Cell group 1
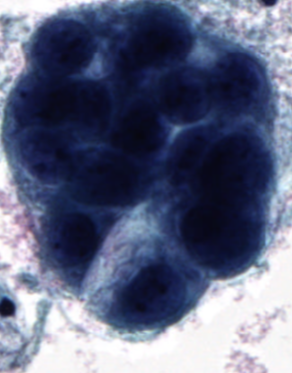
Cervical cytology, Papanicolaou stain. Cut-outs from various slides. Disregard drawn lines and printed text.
Adenocarcinoma, NOS.
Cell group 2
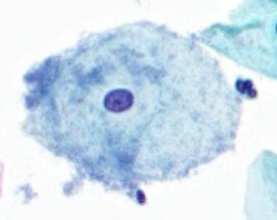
Shift in flora suggestive of bacterial vaginosis.
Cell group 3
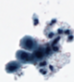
Read as parabasal cell(s).
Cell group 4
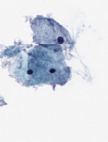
This shows shift in flora suggestive of bacterial vaginosis.